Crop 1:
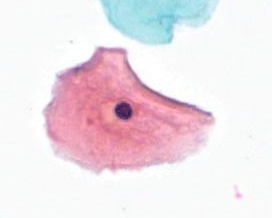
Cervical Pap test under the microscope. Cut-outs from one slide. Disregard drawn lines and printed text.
Finding: superficial squamous cell(s)
Category: normal cellular component
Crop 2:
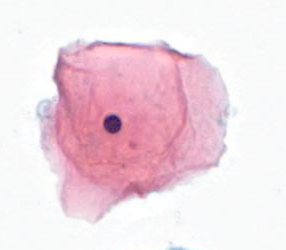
Finding: superficial squamous cell(s)
Category: normal cellular component
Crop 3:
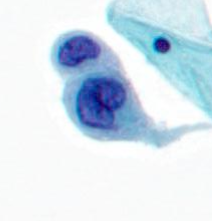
Finding: high-grade squamous intraepithelial lesion (HSIL)
Category: epithelial cell abnormality, squamous
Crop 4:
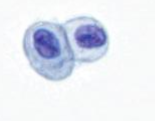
Finding: high-grade squamous intraepithelial lesion (HSIL)
Category: epithelial cell abnormality, squamous
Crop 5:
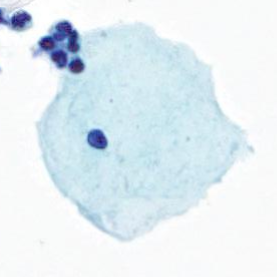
Finding: superficial squamous cell(s)
Category: normal cellular component